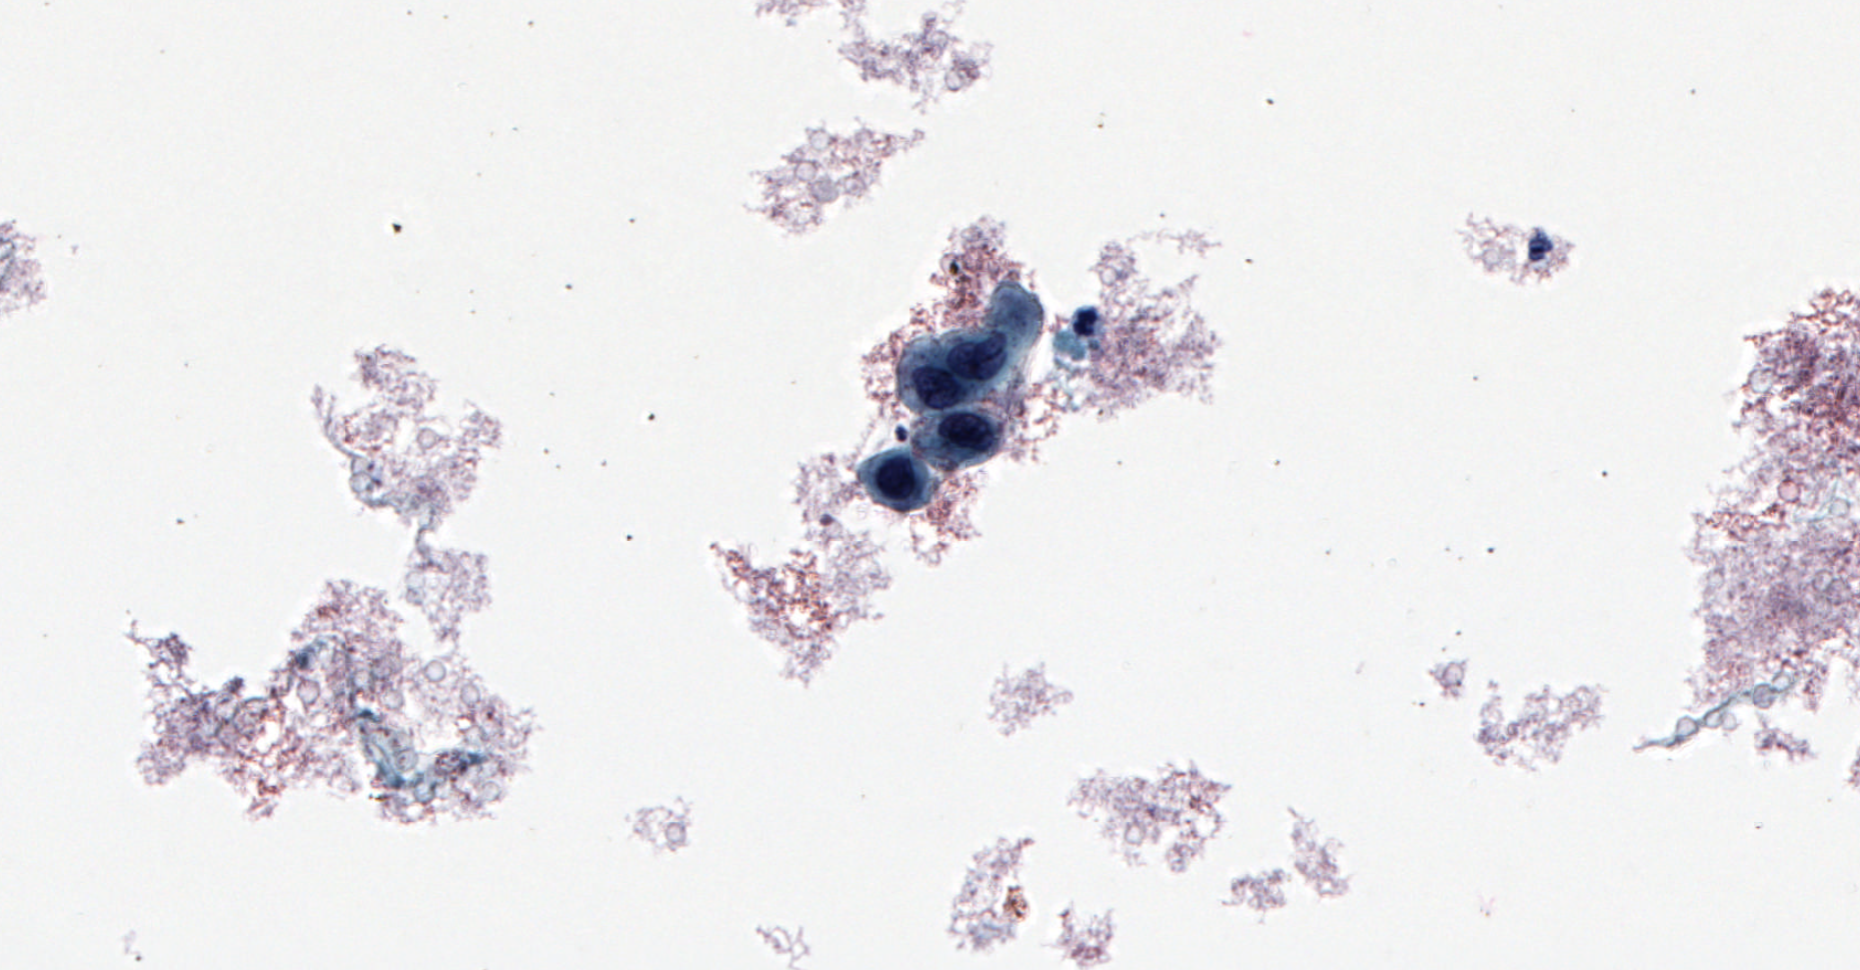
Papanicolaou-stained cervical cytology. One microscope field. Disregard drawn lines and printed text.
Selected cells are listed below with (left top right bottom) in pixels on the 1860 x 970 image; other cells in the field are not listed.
High-grade squamous intraepithelial lesion (HSIL) at (744 203 1154 631)